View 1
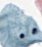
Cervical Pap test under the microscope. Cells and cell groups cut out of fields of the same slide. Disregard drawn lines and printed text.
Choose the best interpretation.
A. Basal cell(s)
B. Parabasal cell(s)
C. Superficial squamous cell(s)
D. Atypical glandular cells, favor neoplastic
C. Superficial squamous cell(s)
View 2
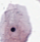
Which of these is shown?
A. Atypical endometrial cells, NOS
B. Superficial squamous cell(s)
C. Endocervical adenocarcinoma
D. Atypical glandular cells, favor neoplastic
B. Superficial squamous cell(s)